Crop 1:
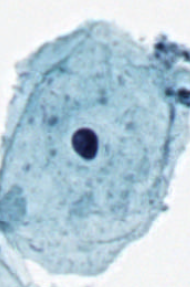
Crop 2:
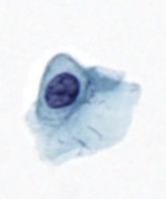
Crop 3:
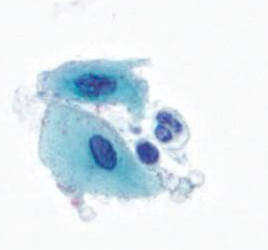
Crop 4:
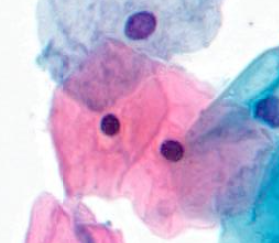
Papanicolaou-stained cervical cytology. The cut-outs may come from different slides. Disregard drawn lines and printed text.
Crop 1: intermediate squamous cell(s)
Crop 2: ASC-US
Crop 3: squamous metaplasia
Crop 4: superficial squamous cell(s)